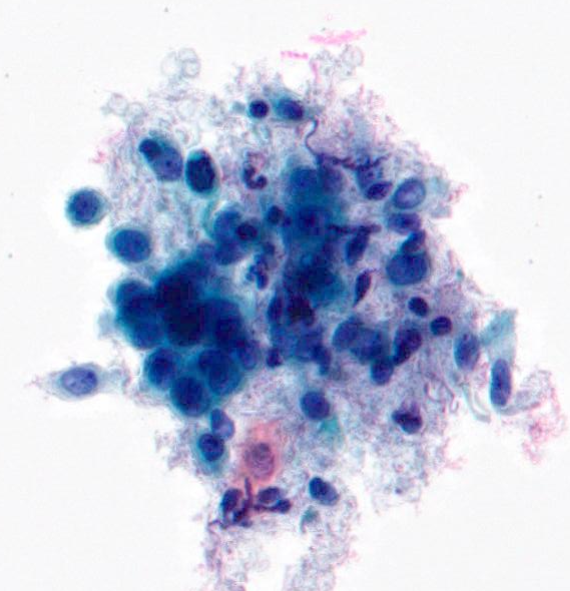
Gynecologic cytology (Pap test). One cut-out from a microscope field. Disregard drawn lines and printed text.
HSIL.